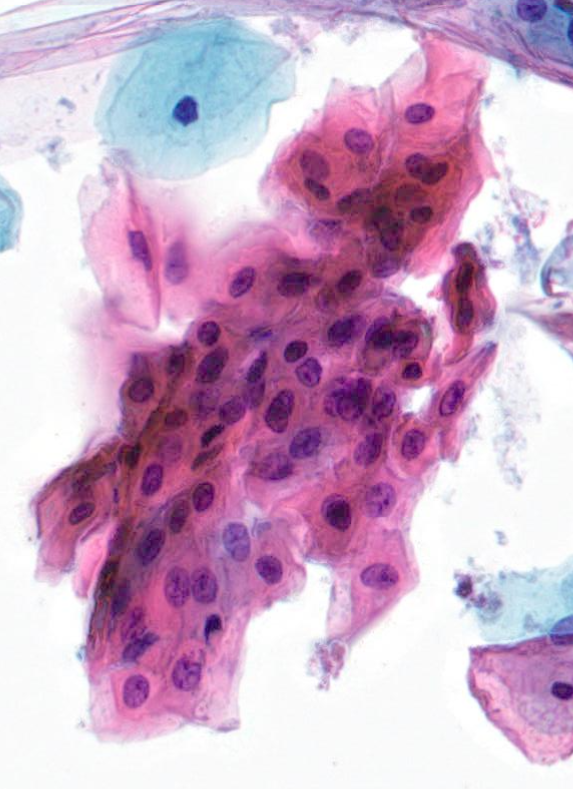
Gynecologic cytology (Pap test).
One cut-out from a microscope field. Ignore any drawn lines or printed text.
This shows ASC-US.